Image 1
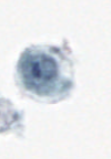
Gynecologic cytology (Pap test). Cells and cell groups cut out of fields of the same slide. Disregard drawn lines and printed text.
Finding: Trichomonas vaginalis
Category: organism
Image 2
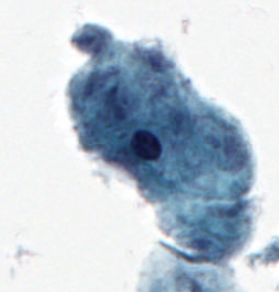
Finding: superficial squamous cell(s)
Category: normal cellular component
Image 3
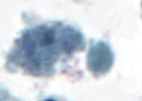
Finding: Trichomonas vaginalis
Category: organism
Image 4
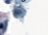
Finding: Trichomonas vaginalis
Category: organism
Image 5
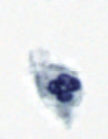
Finding: polymorphonuclear neutrophil(s)